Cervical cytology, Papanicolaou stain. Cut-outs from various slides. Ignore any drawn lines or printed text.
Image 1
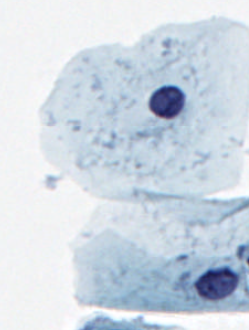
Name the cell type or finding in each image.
Intermediate squamous cell(s).
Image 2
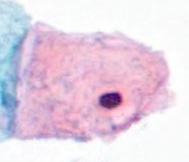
Interpretation: superficial squamous cell(s).
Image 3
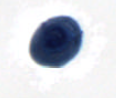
This shows basal cell(s).
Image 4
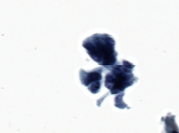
Seen here: atypical glandular cells, favor neoplastic (category: epithelial cell abnormality, glandular).
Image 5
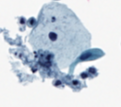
Interpretation: intermediate squamous cell(s).